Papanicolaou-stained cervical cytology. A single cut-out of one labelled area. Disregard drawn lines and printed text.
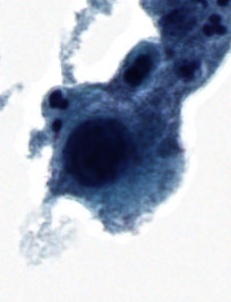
HSIL.